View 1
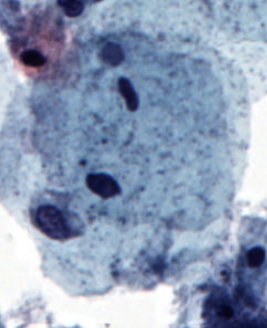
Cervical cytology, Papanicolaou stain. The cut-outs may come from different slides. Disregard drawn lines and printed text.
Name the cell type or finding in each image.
Seen here: intermediate squamous cell(s) (category: normal cellular component).
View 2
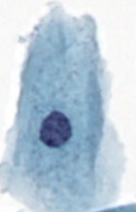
Seen here: intermediate squamous cell(s) (category: normal cellular component).
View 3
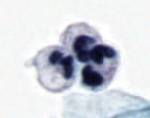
Interpretation: neutrophil(s).
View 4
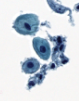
Squamous metaplasia. Category: non-neoplastic finding.